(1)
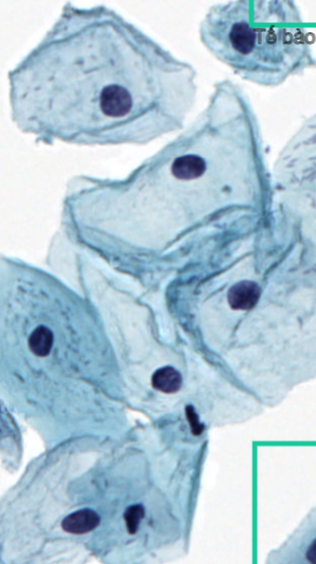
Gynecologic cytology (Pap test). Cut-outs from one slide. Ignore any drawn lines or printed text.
Seen here: intermediate squamous cell(s) (category: normal cellular component).
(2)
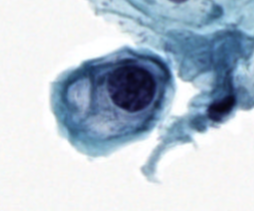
The finding here is LSIL.
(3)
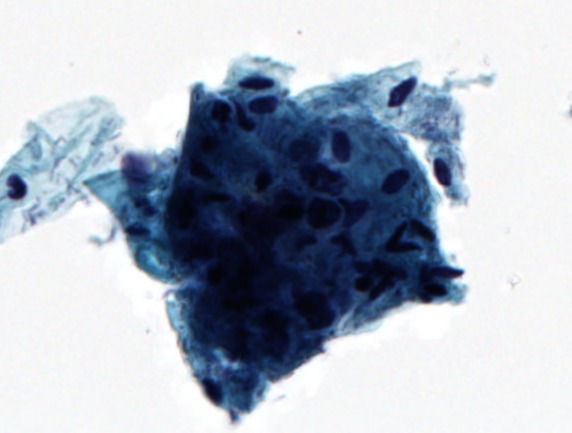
The finding here is squamous cell(s) with repair.
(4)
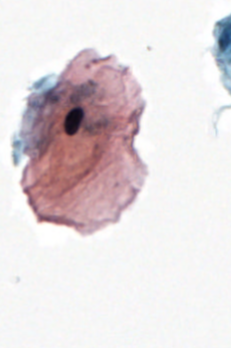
Interpretation: superficial squamous cell(s).
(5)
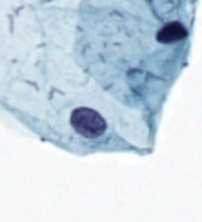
The finding here is intermediate squamous cell(s).
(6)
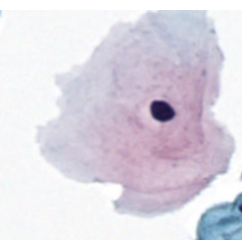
The finding here is superficial squamous cell(s).